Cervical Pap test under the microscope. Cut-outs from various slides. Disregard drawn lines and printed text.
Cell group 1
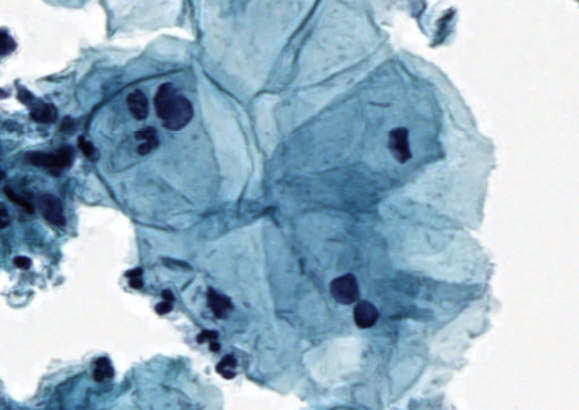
Finding: ASC-US
Category: epithelial cell abnormality, squamous
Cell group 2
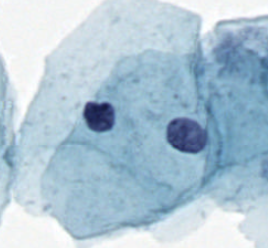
Finding: intermediate squamous cell(s)
Category: normal cellular component
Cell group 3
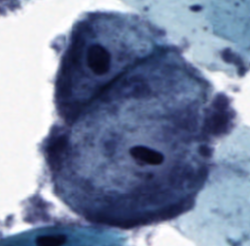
Finding: Gardnerella vaginalis
Category: organism